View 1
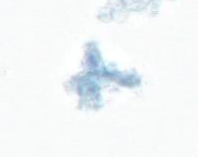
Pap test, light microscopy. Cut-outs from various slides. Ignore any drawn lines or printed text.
{"finding": "Trichomonas vaginalis", "category": "organism"}
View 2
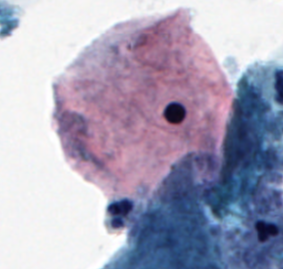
{"finding": "Gardnerella vaginalis", "category": "organism"}
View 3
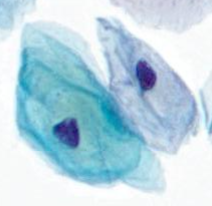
{"finding": "intermediate squamous cell(s)", "category": "normal cellular component"}